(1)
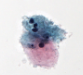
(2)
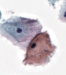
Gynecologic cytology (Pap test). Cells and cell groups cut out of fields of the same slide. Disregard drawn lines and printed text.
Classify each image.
Image 1: superficial squamous cell(s)
Image 2: superficial squamous cell(s)